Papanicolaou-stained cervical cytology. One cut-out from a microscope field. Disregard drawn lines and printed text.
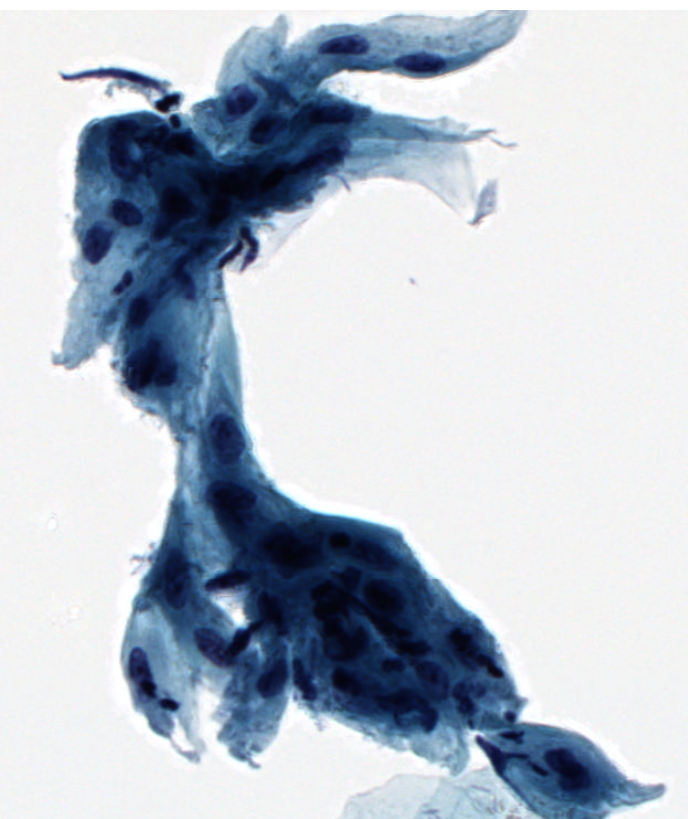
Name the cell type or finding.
Squamous cell(s) with repair.